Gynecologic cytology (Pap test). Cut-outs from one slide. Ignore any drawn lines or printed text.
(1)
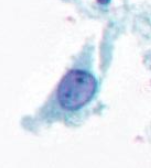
{"finding": "atypical endocervical cells, NOS", "category": "epithelial cell abnormality, glandular"}
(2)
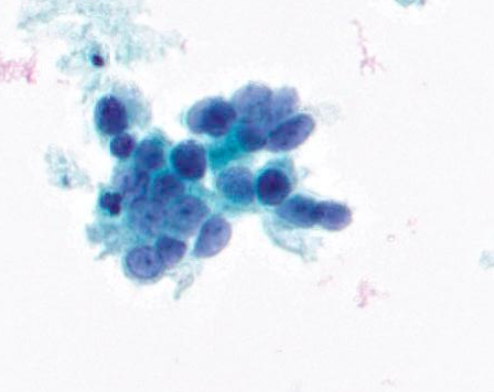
{"finding": "endocervical adenocarcinoma", "category": "epithelial cell abnormality, glandular"}
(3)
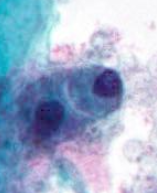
{"finding": "HSIL", "category": "epithelial cell abnormality, squamous"}